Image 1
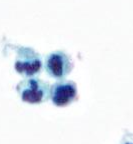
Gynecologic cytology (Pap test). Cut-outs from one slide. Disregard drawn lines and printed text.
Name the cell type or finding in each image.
This shows neutrophil(s).
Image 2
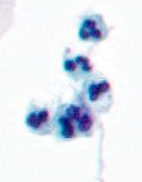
Interpretation: neutrophil(s).
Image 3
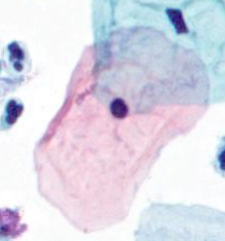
Seen here: superficial squamous cell(s) (category: normal cellular component).
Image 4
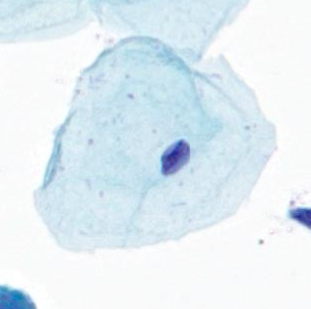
The finding here is intermediate squamous cell(s).